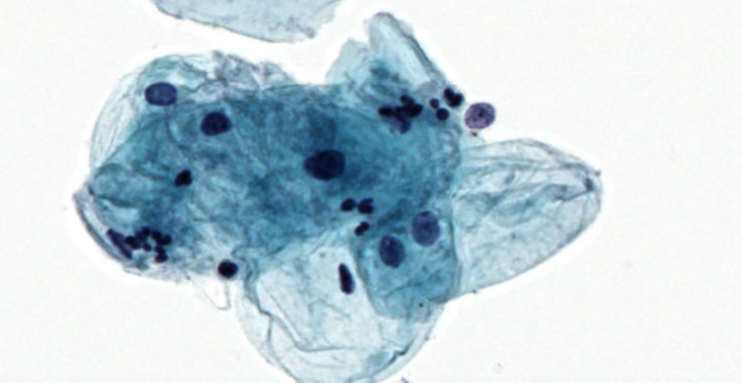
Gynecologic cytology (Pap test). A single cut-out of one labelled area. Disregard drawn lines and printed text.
Intermediate squamous cell(s).